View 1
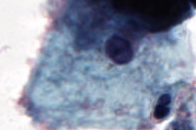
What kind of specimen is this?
Pap test, light microscopy.
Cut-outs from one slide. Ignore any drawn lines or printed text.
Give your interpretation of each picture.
This shows intermediate squamous cell(s).
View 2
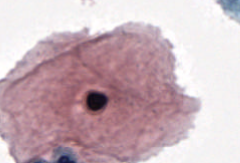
Superficial squamous cell(s). Category: normal cellular component.
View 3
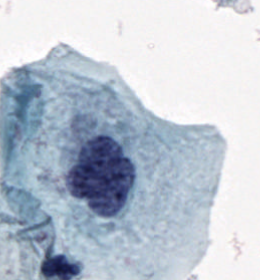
ASC-US. Category: epithelial cell abnormality, squamous.
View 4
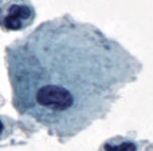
The finding here is intermediate squamous cell(s).
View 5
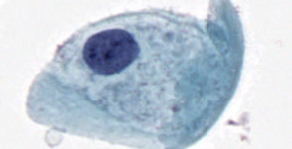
Read as ASC-US.